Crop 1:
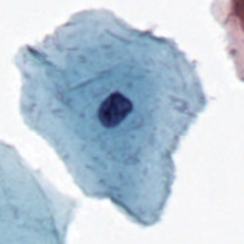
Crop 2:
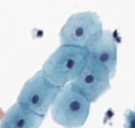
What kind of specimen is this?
Papanicolaou-stained cervical cytology.
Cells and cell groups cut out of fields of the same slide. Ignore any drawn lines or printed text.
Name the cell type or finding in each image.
Crop 1: intermediate squamous cell(s)
Crop 2: intermediate squamous cell(s)